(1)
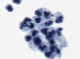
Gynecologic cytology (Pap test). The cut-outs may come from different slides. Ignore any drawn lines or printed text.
{"finding": "neutrophil(s)"}
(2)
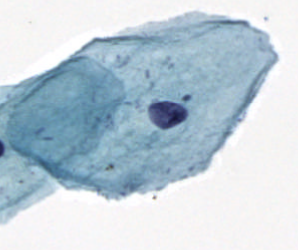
{"finding": "intermediate squamous cell(s)", "category": "normal cellular component"}